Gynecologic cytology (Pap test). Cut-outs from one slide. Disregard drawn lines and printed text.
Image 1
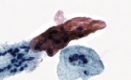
This shows superficial squamous cell(s).
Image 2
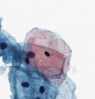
Interpretation: superficial squamous cell(s).
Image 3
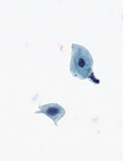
Read as squamous metaplasia.